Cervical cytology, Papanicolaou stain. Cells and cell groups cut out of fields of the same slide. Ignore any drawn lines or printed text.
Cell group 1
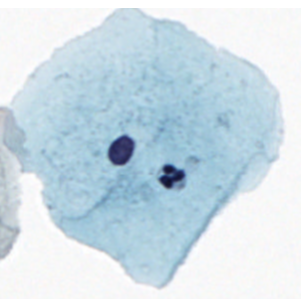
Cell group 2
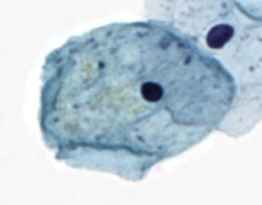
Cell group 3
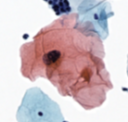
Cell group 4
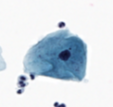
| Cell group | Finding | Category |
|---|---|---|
| 1 | intermediate squamous cell(s) | normal cellular component |
| 2 | superficial squamous cell(s) | normal cellular component |
| 3 | atypical squamous cells of undetermined significance (ASC-US) | epithelial cell abnormality, squamous |
| 4 | atypical squamous cells of undetermined significance (ASC-US) | epithelial cell abnormality, squamous |